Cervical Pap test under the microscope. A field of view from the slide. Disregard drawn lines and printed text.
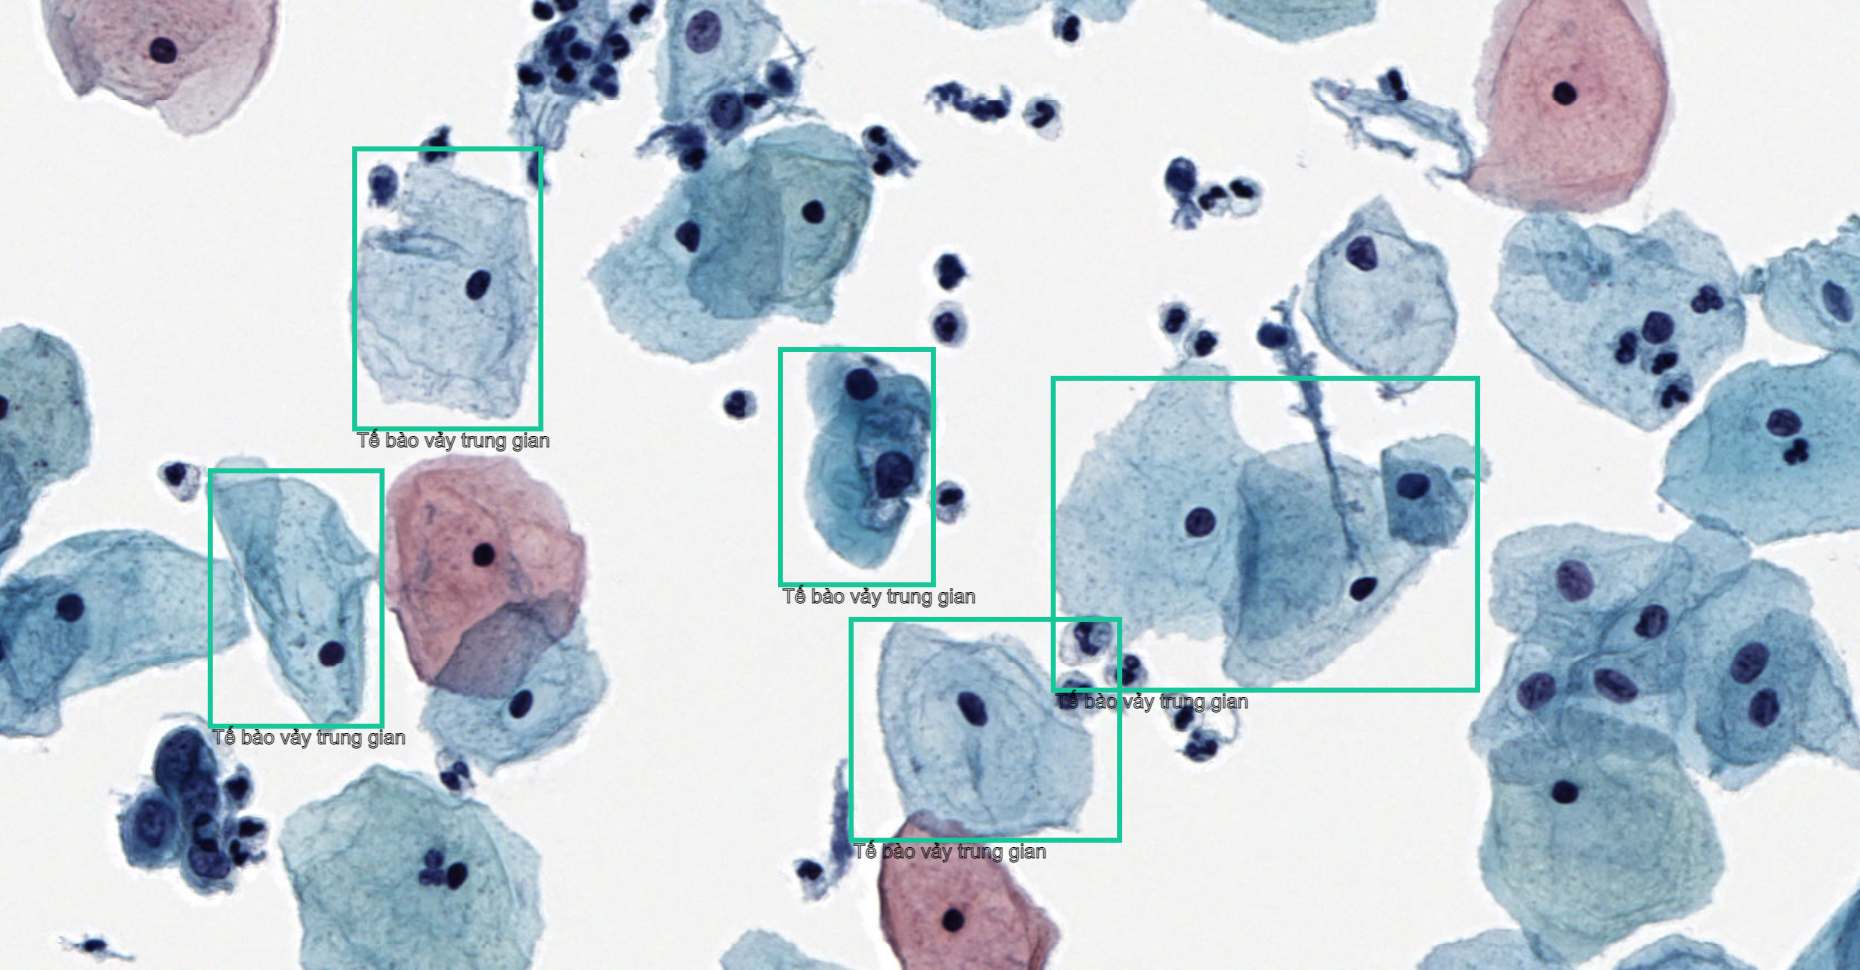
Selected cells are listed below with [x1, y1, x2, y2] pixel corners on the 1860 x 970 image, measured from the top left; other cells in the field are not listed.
Parabasal cell(s) at [79, 722, 258, 918]
Intermediate squamous cell(s) at [210, 471, 382, 726]
Intermediate squamous cell(s) at [255, 755, 597, 970]
Intermediate squamous cell(s) at [355, 149, 541, 429]
Superficial squamous cell(s) at [356, 448, 610, 702]
Intermediate squamous cell(s) at [617, 153, 918, 354]
Atypical squamous cells of undetermined significance (ASC-US) at [780, 350, 933, 585]
Intermediate squamous cell(s) at [851, 619, 1120, 840]
Intermediate squamous cell(s) at [1053, 378, 1478, 690]
Atypical squamous cells of undetermined significance (ASC-US) at [1306, 194, 1483, 403]
Superficial squamous cell(s) at [1467, 0, 1681, 231]
Intermediate squamous cell(s) at [1505, 202, 1742, 426]
Intermediate squamous cell(s) at [1518, 531, 1818, 904]